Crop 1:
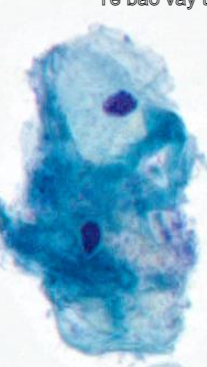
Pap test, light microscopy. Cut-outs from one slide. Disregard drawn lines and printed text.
{"finding": "Gardnerella vaginalis", "category": "organism"}
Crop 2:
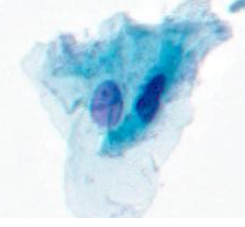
{"finding": "intermediate squamous cell(s)", "category": "normal cellular component"}
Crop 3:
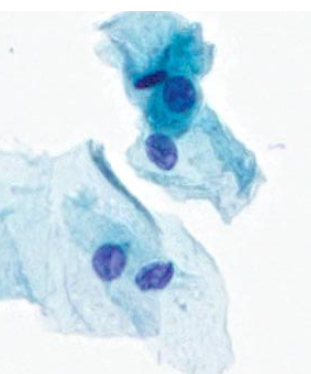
{"finding": "intermediate squamous cell(s)", "category": "normal cellular component"}
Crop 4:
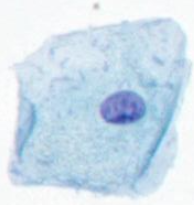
{"finding": "intermediate squamous cell(s)", "category": "normal cellular component"}
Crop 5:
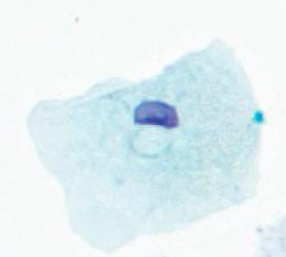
{"finding": "intermediate squamous cell(s)", "category": "normal cellular component"}